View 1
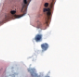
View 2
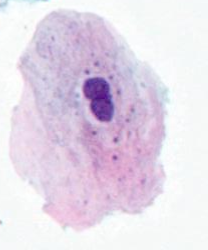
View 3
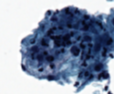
Cervical cytology, Papanicolaou stain.
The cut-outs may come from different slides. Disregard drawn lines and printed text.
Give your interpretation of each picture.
View 1: Trichomonas vaginalis
View 2: atypical squamous cells of undetermined significance (ASC-US)
View 3: neutrophil(s)